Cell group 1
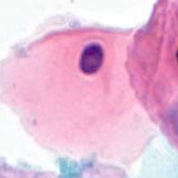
Papanicolaou-stained cervical cytology.
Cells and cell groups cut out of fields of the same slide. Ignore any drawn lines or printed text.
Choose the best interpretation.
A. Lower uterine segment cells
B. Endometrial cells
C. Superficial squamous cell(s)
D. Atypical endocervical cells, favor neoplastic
C. Superficial squamous cell(s)
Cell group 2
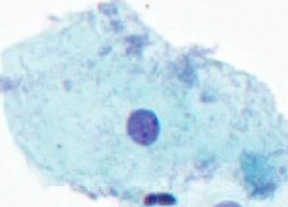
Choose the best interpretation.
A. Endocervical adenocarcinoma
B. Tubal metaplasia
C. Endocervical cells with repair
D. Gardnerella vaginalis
D. Gardnerella vaginalis
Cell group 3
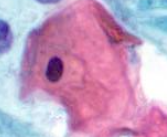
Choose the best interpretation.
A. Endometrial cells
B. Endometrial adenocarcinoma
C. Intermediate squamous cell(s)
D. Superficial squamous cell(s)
D. Superficial squamous cell(s)